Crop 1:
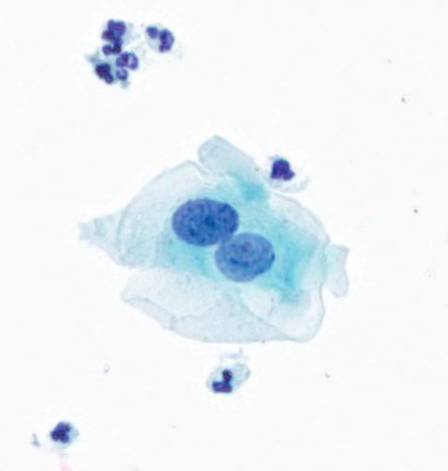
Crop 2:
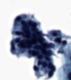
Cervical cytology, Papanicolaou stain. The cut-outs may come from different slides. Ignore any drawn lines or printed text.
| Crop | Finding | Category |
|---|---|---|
| 1 | low-grade squamous intraepithelial lesion (LSIL) | epithelial cell abnormality, squamous |
| 2 | endocervical glandular cell(s) | normal cellular component |